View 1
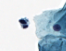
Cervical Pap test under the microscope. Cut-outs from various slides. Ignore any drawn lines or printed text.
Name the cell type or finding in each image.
The finding here is neutrophil(s).
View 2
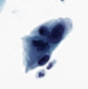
ASC-H. Category: epithelial cell abnormality, squamous.
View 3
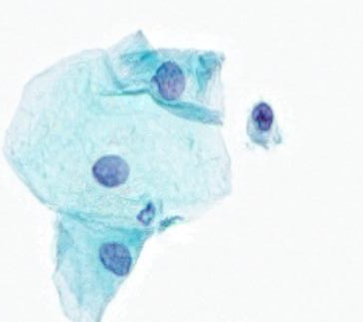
The finding here is intermediate squamous cell(s).